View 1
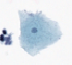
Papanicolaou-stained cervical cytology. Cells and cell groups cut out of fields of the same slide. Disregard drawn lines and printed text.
Superficial squamous cell(s).
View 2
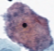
This shows Gardnerella vaginalis.
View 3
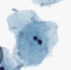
Read as superficial squamous cell(s).
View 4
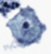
Seen here: Gardnerella vaginalis (category: organism).
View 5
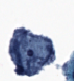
Seen here: Gardnerella vaginalis (category: organism).
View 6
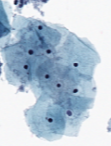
The finding here is intermediate squamous cell(s).
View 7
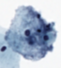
Interpretation: Gardnerella vaginalis.
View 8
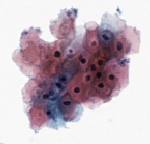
Read as superficial squamous cell(s).